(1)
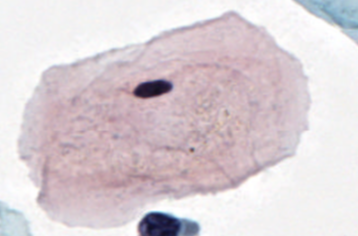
Cervical Pap test under the microscope.
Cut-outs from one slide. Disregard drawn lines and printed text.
{"finding": "superficial squamous cell(s)", "category": "normal cellular component"}
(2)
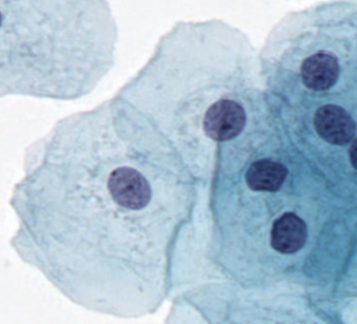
{"finding": "intermediate squamous cell(s)", "category": "normal cellular component"}
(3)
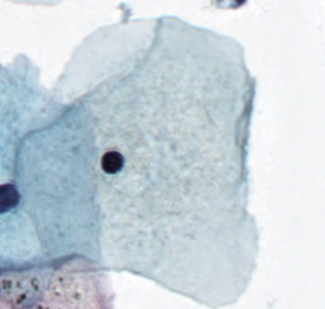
{"finding": "superficial squamous cell(s)", "category": "normal cellular component"}
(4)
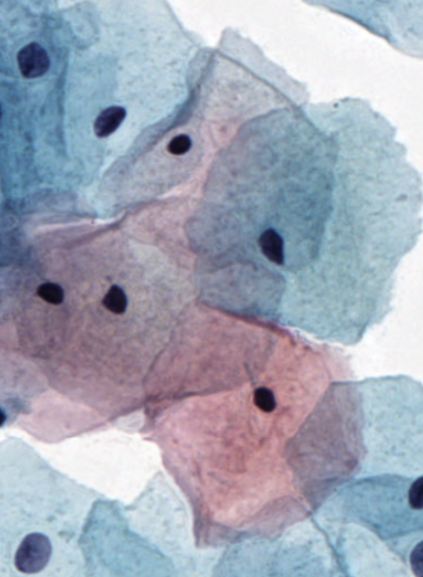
{"finding": "superficial squamous cell(s)", "category": "normal cellular component"}
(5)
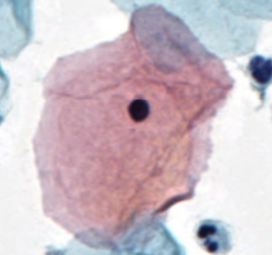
{"finding": "superficial squamous cell(s)", "category": "normal cellular component"}